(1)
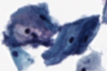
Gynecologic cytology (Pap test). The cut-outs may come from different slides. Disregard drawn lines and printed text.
Interpretation: Gardnerella vaginalis.
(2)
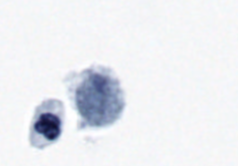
The finding here is Trichomonas vaginalis.
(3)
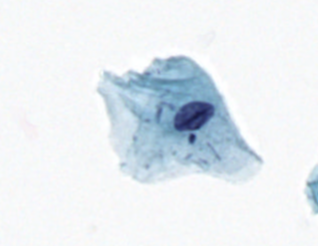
Seen here: intermediate squamous cell(s) (category: normal cellular component).
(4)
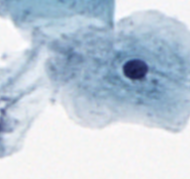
Intermediate squamous cell(s). Category: normal cellular component.
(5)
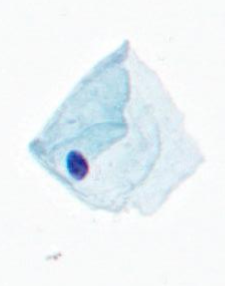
Read as superficial squamous cell(s).